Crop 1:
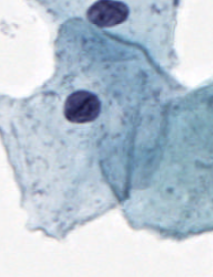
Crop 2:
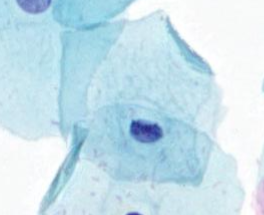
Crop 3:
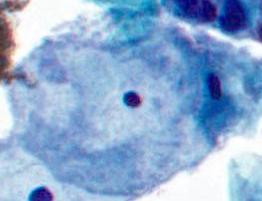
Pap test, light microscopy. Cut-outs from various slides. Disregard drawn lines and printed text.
Crop 1: intermediate squamous cell(s)
Crop 2: intermediate squamous cell(s)
Crop 3: shift in flora suggestive of bacterial vaginosis